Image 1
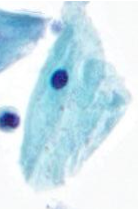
Pap test, light microscopy.
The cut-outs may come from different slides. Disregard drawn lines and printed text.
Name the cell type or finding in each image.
Seen here: intermediate squamous cell(s) (category: normal cellular component).
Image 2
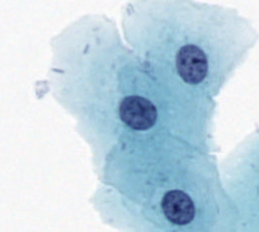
Intermediate squamous cell(s).